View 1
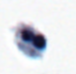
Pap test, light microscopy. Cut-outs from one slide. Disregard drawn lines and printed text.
Finding: neutrophil(s)
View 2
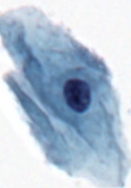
Finding: intermediate squamous cell(s)
Category: normal cellular component
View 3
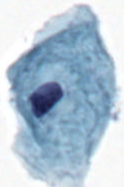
Finding: intermediate squamous cell(s)
Category: normal cellular component
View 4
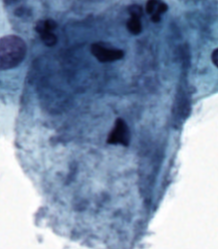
Finding: Gardnerella vaginalis
Category: organism